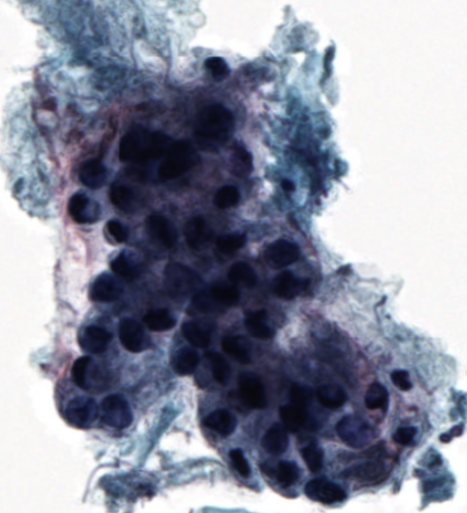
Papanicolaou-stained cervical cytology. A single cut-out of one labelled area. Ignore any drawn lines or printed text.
Finding: endocervical glandular cell(s)
Category: normal cellular component